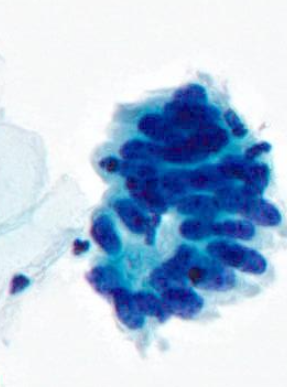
Gynecologic cytology (Pap test).
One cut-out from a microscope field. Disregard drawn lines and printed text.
{"finding": "atypical endocervical cells, NOS", "category": "epithelial cell abnormality, glandular"}